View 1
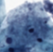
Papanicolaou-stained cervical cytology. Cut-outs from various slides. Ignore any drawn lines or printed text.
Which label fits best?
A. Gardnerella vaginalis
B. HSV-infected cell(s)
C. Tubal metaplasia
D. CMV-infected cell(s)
A. Gardnerella vaginalis
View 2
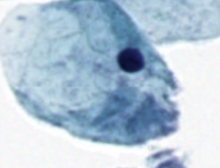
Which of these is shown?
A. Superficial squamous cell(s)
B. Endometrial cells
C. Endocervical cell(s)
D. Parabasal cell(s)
A. Superficial squamous cell(s)
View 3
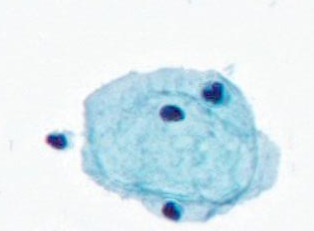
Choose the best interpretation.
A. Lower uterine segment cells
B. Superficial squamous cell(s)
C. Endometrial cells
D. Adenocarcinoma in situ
B. Superficial squamous cell(s)